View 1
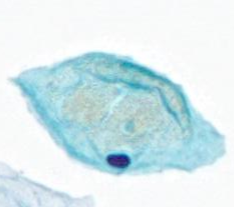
Cervical Pap test under the microscope.
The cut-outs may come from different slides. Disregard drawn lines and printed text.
This shows superficial squamous cell(s).
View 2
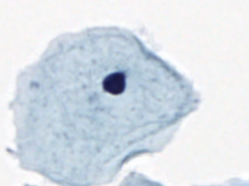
Interpretation: superficial squamous cell(s).
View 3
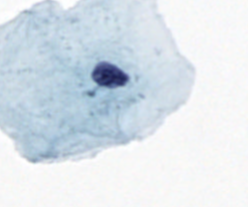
Read as intermediate squamous cell(s).
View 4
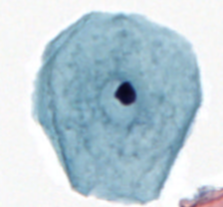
The finding here is superficial squamous cell(s).
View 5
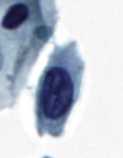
Read as high-grade squamous intraepithelial lesion (HSIL).
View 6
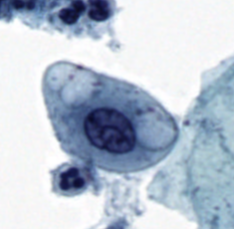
This shows squamous metaplasia.